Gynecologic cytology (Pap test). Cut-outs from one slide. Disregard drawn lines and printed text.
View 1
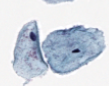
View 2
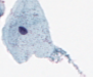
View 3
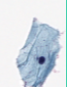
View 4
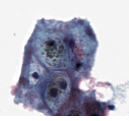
View 1: intermediate squamous cell(s)
View 2: intermediate squamous cell(s)
View 3: intermediate squamous cell(s)
View 4: atypical squamous cells of undetermined significance (ASC-US)